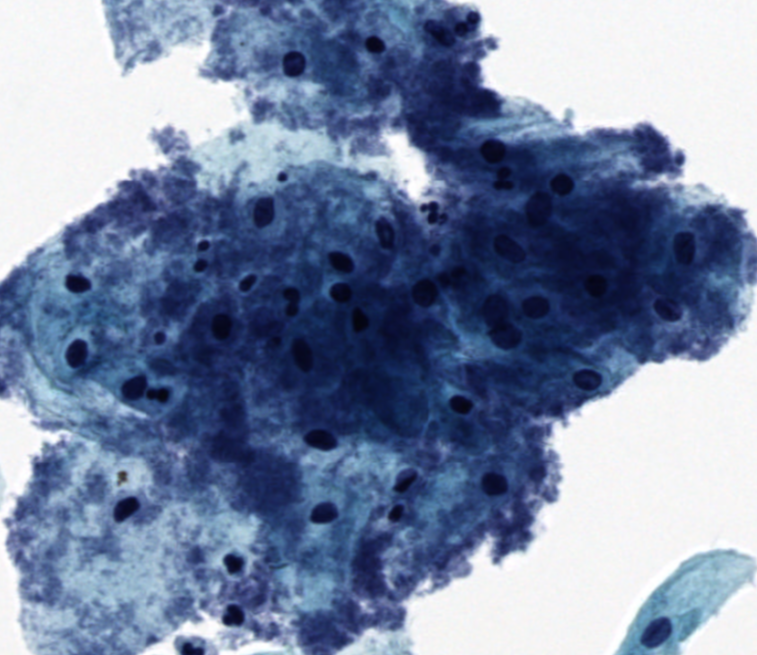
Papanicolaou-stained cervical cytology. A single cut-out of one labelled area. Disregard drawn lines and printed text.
Finding: Gardnerella vaginalis (shift in flora suggestive of bacterial vaginosis)
Category: organism